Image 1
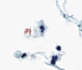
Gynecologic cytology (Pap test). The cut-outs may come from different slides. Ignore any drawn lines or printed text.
Finding: neutrophil(s)
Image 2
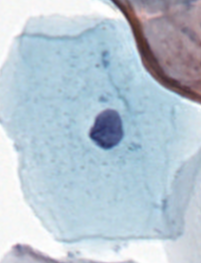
Finding: intermediate squamous cell(s)
Category: normal cellular component
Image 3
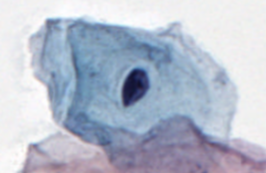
Finding: intermediate squamous cell(s)
Category: normal cellular component
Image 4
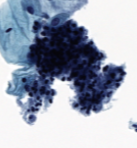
Finding: neutrophil(s)
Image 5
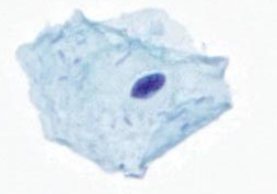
Finding: intermediate squamous cell(s)
Category: normal cellular component